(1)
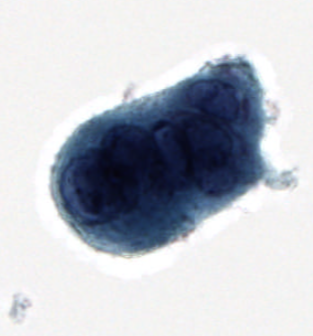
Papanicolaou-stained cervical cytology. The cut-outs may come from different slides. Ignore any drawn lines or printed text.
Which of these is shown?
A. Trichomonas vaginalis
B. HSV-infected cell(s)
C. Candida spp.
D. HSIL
B. HSV-infected cell(s)
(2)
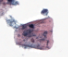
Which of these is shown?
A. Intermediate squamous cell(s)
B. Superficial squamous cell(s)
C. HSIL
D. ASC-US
B. Superficial squamous cell(s)